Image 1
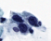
Gynecologic cytology (Pap test).
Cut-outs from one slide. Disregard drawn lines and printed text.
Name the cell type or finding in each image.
Interpretation: HSIL.
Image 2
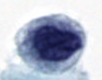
HSIL.
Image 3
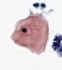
This shows superficial squamous cell(s).
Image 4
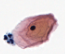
Seen here: superficial squamous cell(s) (category: normal cellular component).
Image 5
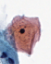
The finding here is superficial squamous cell(s).
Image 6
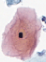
Seen here: superficial squamous cell(s) (category: normal cellular component).
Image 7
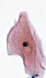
The finding here is superficial squamous cell(s).
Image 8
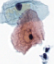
This shows superficial squamous cell(s).